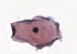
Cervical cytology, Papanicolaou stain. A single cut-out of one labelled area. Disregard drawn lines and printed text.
Interpretation: superficial squamous cell(s).